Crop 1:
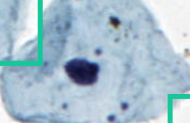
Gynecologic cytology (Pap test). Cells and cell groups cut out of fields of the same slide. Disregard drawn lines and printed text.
Intermediate squamous cell(s).
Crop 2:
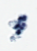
This shows neutrophil(s).
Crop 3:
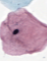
This shows superficial squamous cell(s).
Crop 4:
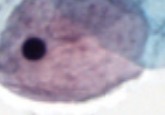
Superficial squamous cell(s).
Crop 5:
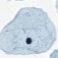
Read as superficial squamous cell(s).
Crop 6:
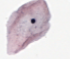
Seen here: superficial squamous cell(s) (category: normal cellular component).